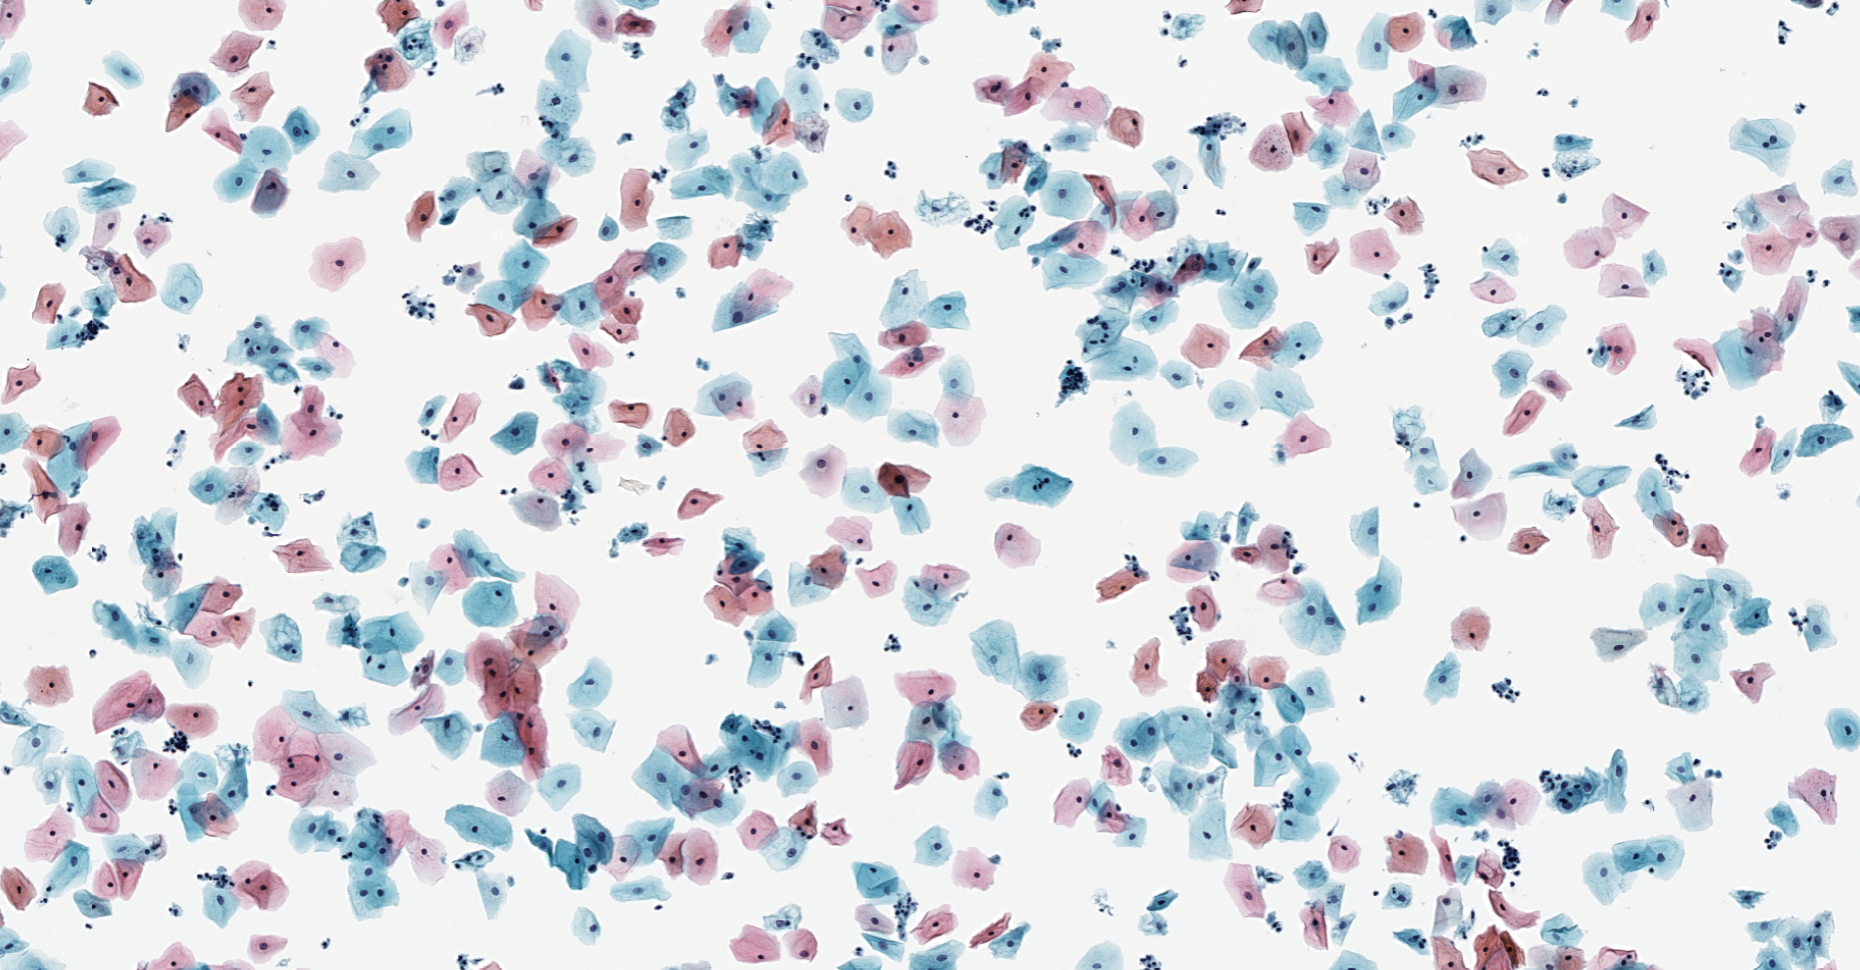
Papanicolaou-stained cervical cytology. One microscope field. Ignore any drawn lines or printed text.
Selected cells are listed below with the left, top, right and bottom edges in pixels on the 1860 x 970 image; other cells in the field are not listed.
- left=837, top=407, right=1004, bottom=572: keratotic change